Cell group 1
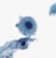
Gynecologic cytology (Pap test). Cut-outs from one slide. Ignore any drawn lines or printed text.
Finding: squamous metaplasia
Category: non-neoplastic finding
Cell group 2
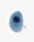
Finding: squamous metaplasia
Category: non-neoplastic finding